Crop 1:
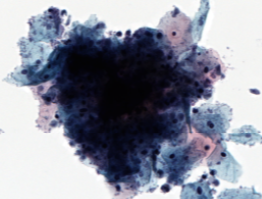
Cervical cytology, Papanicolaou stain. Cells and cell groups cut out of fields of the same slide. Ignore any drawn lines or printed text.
Finding: Gardnerella vaginalis
Category: organism
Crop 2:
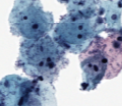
Finding: Gardnerella vaginalis
Category: organism
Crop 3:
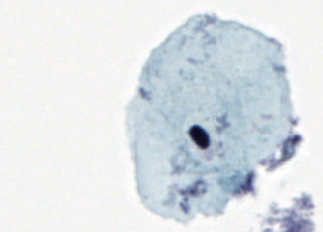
Finding: Gardnerella vaginalis
Category: organism
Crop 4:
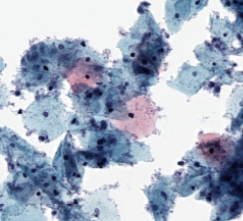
Finding: Gardnerella vaginalis
Category: organism
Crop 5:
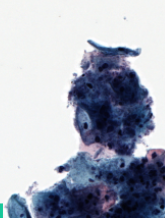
Finding: Gardnerella vaginalis
Category: organism
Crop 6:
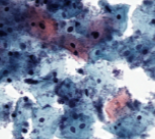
Finding: Gardnerella vaginalis
Category: organism